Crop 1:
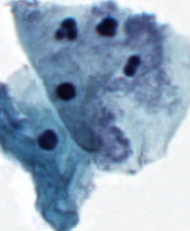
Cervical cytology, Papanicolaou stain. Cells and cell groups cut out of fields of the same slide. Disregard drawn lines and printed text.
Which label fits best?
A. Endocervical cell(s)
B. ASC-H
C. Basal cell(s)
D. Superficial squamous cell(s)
D. Superficial squamous cell(s)
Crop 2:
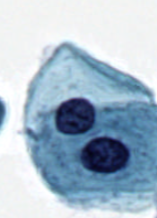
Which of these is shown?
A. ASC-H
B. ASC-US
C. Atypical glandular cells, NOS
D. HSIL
B. ASC-US